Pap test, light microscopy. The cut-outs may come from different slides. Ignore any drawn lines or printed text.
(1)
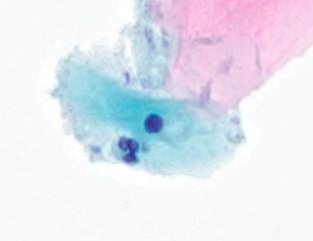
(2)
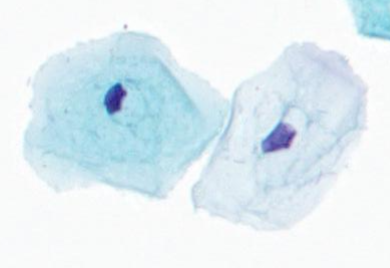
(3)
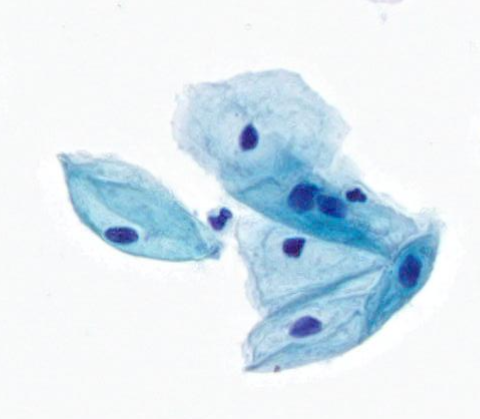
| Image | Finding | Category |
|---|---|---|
| 1 | Trichomonas vaginalis | organism |
| 2 | intermediate squamous cell(s) | normal cellular component |
| 3 | intermediate squamous cell(s) | normal cellular component |